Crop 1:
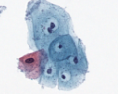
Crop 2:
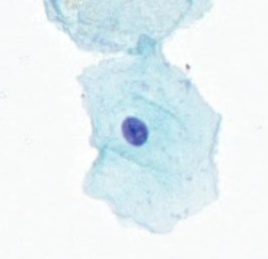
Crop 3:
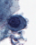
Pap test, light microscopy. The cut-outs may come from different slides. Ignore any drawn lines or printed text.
Crop 1: superficial squamous cell(s)
Crop 2: intermediate squamous cell(s)
Crop 3: ASC-H